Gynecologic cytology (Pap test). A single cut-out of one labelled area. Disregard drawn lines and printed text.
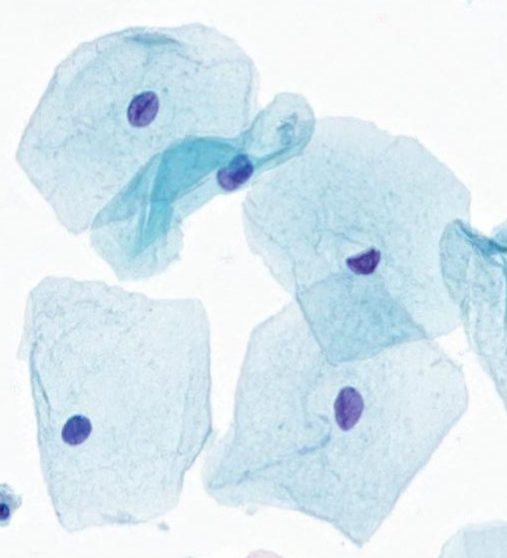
{"finding": "intermediate squamous cell(s)", "category": "normal cellular component"}